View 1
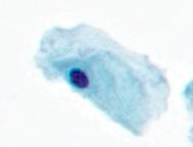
Papanicolaou-stained cervical cytology.
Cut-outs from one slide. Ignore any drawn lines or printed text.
{"finding": "superficial squamous cell(s)", "category": "normal cellular component"}
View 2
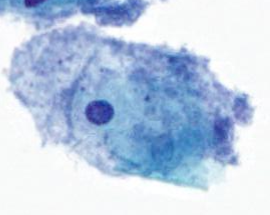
{"finding": "Gardnerella vaginalis", "category": "organism"}